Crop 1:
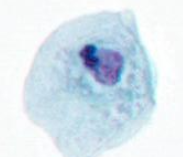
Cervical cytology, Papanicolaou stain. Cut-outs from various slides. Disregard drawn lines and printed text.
{"finding": "superficial squamous cell(s)", "category": "normal cellular component"}
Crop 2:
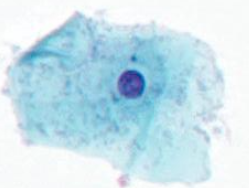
{"finding": "superficial squamous cell(s)", "category": "normal cellular component"}
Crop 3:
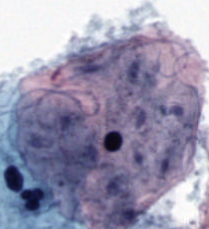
{"finding": "superficial squamous cell(s)", "category": "normal cellular component"}